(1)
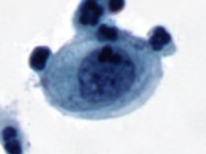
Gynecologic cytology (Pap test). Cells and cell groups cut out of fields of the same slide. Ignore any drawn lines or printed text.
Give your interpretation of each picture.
Squamous metaplasia.
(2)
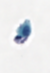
This shows parabasal cell(s).